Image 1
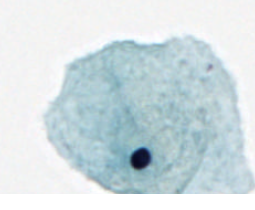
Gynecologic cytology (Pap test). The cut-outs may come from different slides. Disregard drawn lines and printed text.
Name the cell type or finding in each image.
Intermediate squamous cell(s). Category: normal cellular component.
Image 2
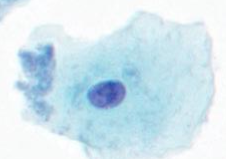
Read as intermediate squamous cell(s).
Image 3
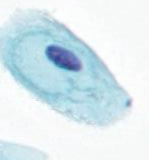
Intermediate squamous cell(s).
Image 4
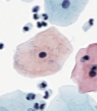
Seen here: superficial squamous cell(s) (category: normal cellular component).
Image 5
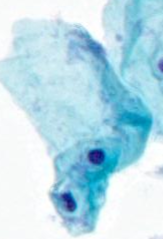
Intermediate squamous cell(s).
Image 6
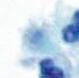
Interpretation: Trichomonas vaginalis.